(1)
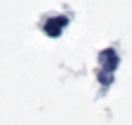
Papanicolaou-stained cervical cytology.
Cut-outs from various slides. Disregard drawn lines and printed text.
Finding: polymorphonuclear neutrophil(s)
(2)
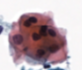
Finding: atypical squamous cells of undetermined significance (ASC-US)
Category: epithelial cell abnormality, squamous
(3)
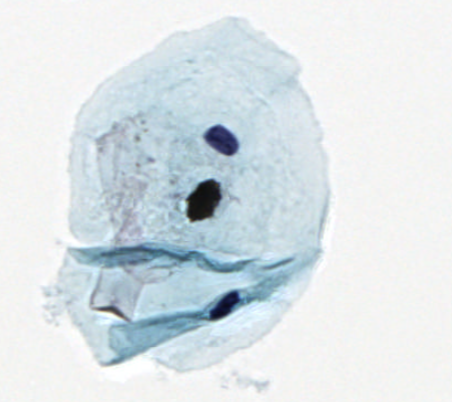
Finding: intermediate squamous cell(s)
Category: normal cellular component